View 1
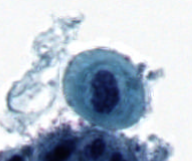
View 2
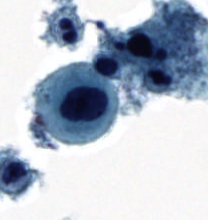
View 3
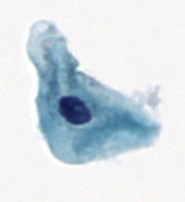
Papanicolaou-stained cervical cytology.
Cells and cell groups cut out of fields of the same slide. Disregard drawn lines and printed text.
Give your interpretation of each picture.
View 1: parabasal cell(s)
View 2: atypical squamous cells, cannot exclude HSIL (ASC-H)
View 3: intermediate squamous cell(s)